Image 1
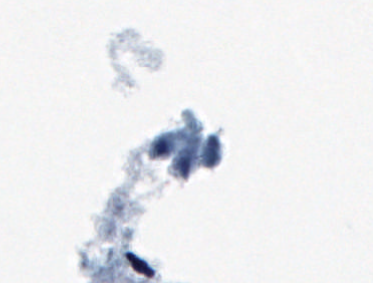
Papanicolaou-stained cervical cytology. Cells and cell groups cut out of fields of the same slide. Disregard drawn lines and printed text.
Interpretation: Trichomonas vaginalis.
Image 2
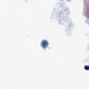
Seen here: Trichomonas vaginalis (category: organism).